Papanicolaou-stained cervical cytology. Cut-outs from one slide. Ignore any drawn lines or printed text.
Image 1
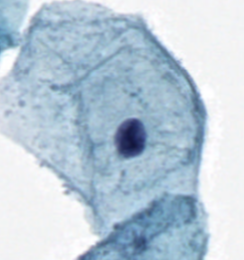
Intermediate squamous cell(s). Category: normal cellular component.
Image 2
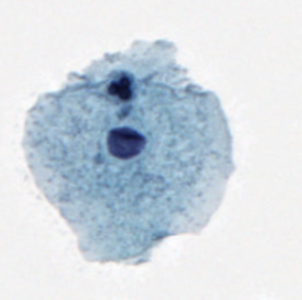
Interpretation: intermediate squamous cell(s).
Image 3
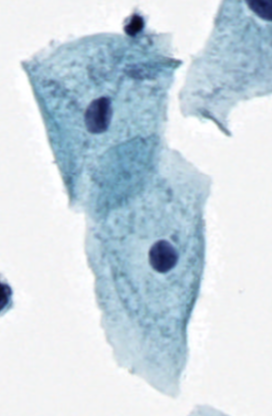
The finding here is intermediate squamous cell(s).
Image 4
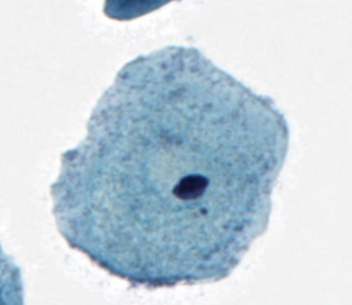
Interpretation: superficial squamous cell(s).
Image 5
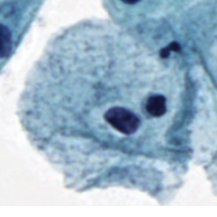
Read as intermediate squamous cell(s).
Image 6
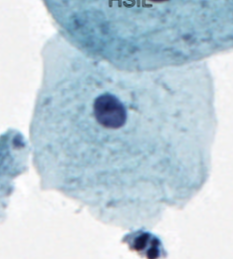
The finding here is intermediate squamous cell(s).